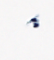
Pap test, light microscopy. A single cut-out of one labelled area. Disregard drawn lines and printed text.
{"finding": "neutrophil(s)"}